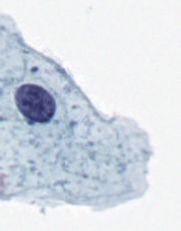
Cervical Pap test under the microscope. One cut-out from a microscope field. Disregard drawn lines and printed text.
The finding here is intermediate squamous cell(s).